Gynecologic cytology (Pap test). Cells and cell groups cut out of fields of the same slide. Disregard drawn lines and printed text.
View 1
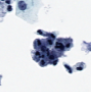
Interpretation: neutrophil(s).
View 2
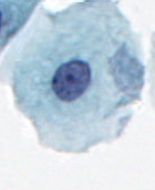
Interpretation: intermediate squamous cell(s).
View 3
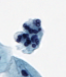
Read as neutrophil(s).
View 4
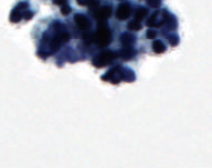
This shows neutrophil(s).
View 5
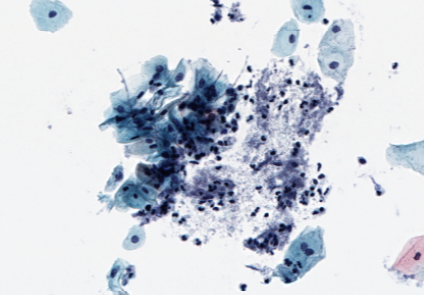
Read as fungal organisms morphologically consistent with Candida spp.
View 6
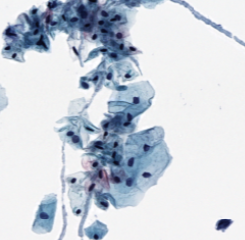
Interpretation: fungal organisms morphologically consistent with Candida spp.
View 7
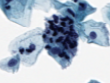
Read as neutrophil(s).
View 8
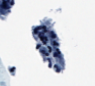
Neutrophil(s).